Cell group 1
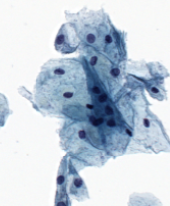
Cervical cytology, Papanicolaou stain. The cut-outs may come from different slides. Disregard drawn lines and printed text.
Intermediate squamous cell(s).
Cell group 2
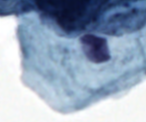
Intermediate squamous cell(s).
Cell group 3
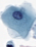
Intermediate squamous cell(s). Category: normal cellular component.
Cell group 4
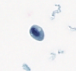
Seen here: parabasal cell(s) (category: normal cellular component).
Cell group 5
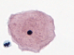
Read as superficial squamous cell(s).
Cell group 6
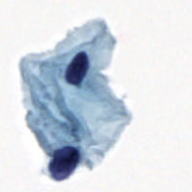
Read as intermediate squamous cell(s).